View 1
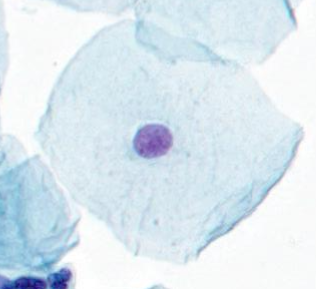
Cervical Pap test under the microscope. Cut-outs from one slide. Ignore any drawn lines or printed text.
Intermediate squamous cell(s). Category: normal cellular component.
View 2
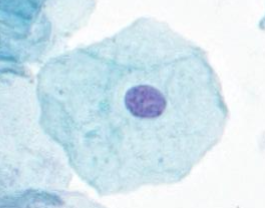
Read as intermediate squamous cell(s).
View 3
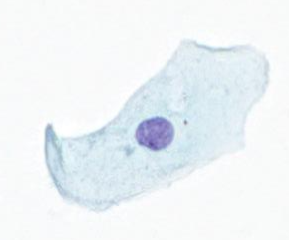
Seen here: intermediate squamous cell(s) (category: normal cellular component).
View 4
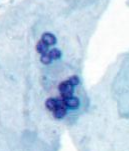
Read as polymorphonuclear neutrophil(s).
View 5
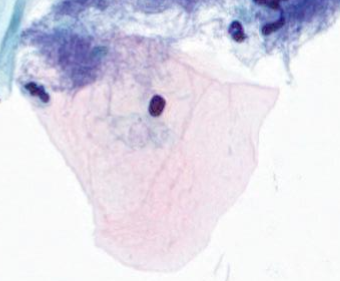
Superficial squamous cell(s).
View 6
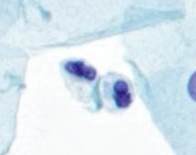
Read as polymorphonuclear neutrophil(s).